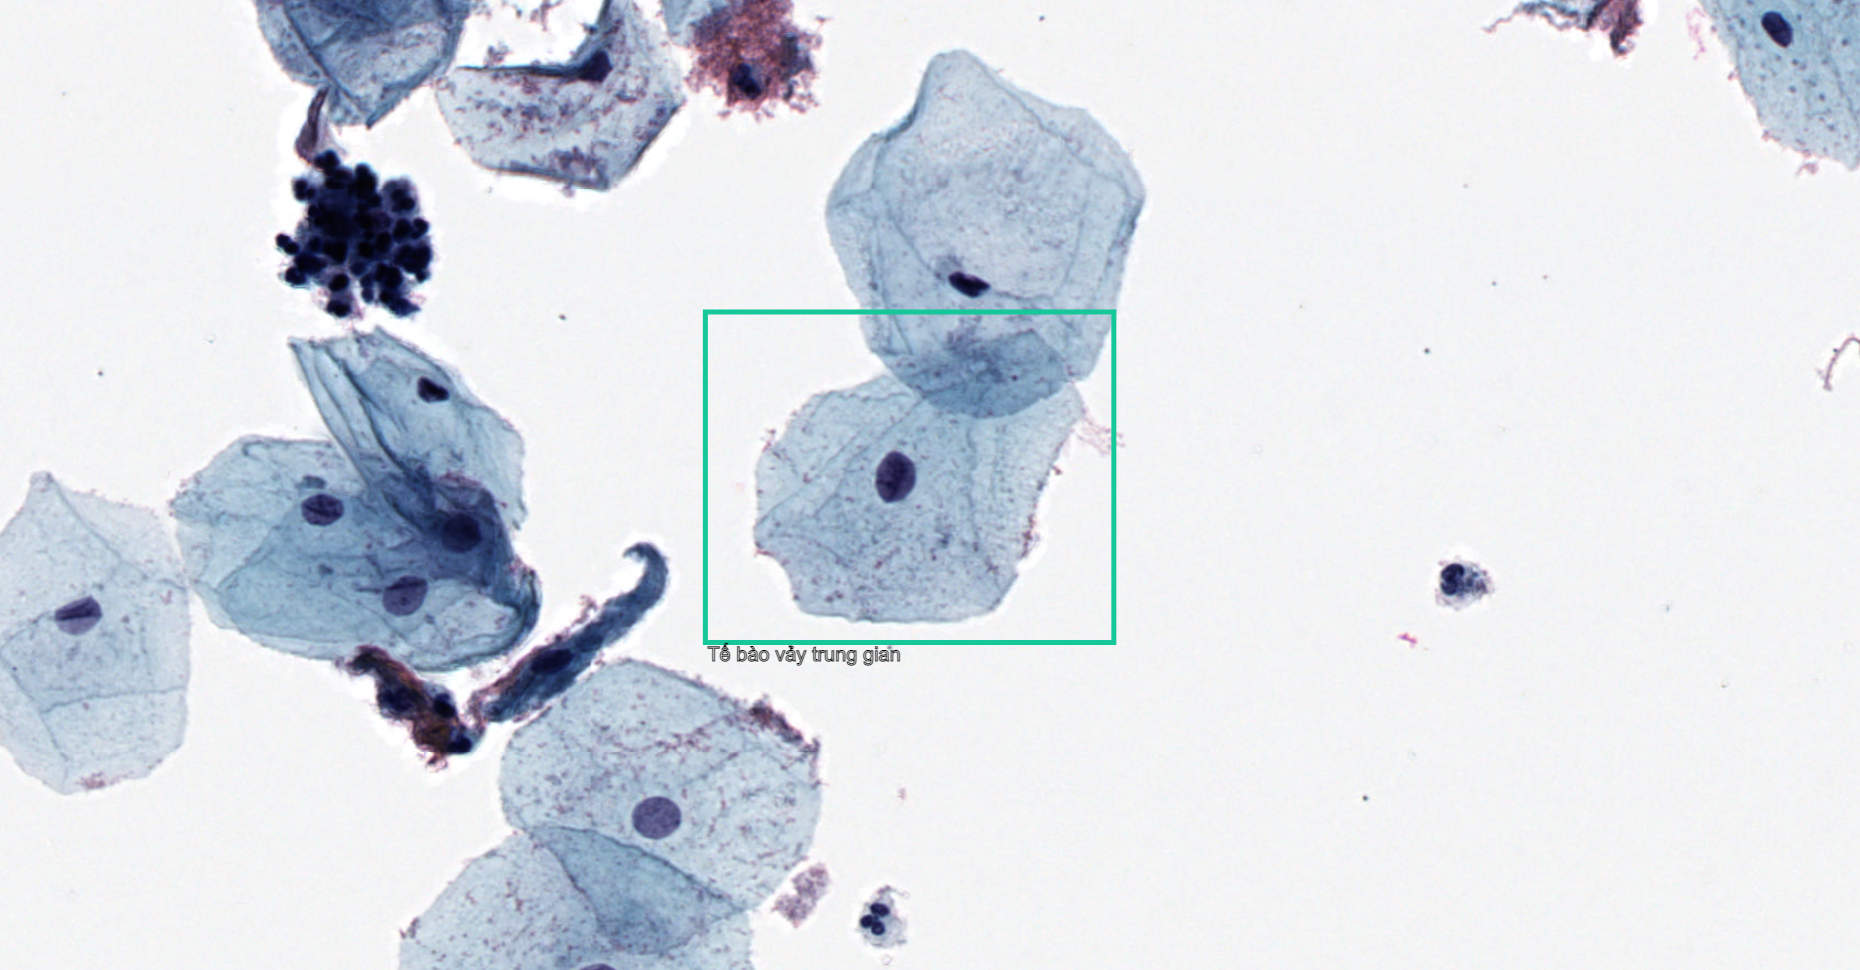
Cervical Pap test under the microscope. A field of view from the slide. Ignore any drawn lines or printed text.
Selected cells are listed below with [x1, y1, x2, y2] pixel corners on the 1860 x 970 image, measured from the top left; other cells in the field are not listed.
1. Intermediate squamous cell(s): [141, 328, 575, 700]
2. Intermediate squamous cell(s): [459, 630, 864, 947]
3. Intermediate squamous cell(s): [705, 312, 1114, 643]